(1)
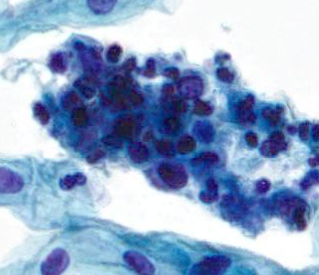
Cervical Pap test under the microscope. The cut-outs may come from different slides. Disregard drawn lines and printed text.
Finding: HSIL
Category: epithelial cell abnormality, squamous
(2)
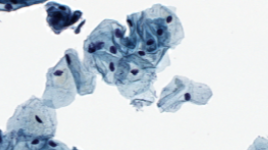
Finding: intermediate squamous cell(s)
Category: normal cellular component
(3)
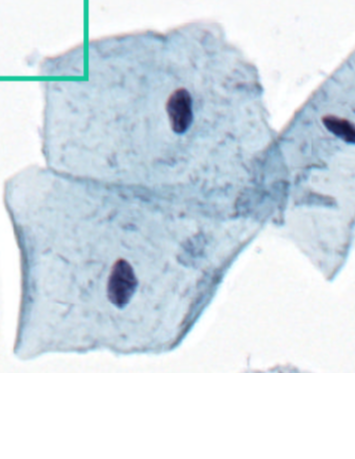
Finding: superficial squamous cell(s)
Category: normal cellular component
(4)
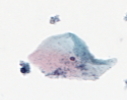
Finding: superficial squamous cell(s)
Category: normal cellular component
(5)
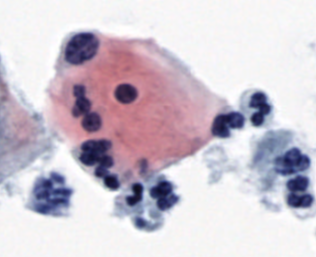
Finding: superficial squamous cell(s)
Category: normal cellular component
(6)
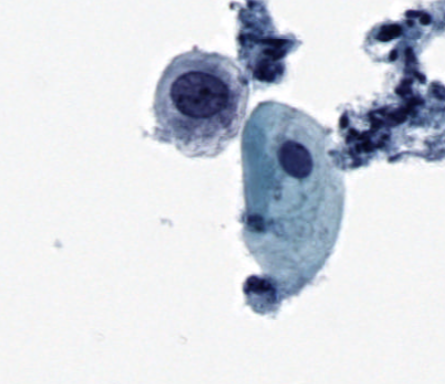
Finding: squamous metaplasia
Category: non-neoplastic finding